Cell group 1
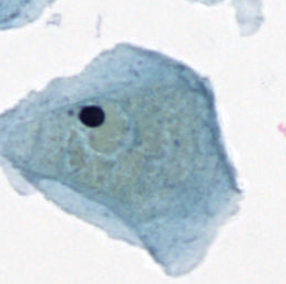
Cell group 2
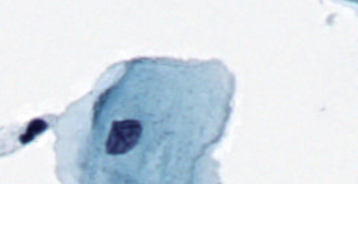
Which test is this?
Papanicolaou-stained cervical cytology.
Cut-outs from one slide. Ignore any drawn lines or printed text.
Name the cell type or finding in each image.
Cell group 1: superficial squamous cell(s)
Cell group 2: intermediate squamous cell(s)